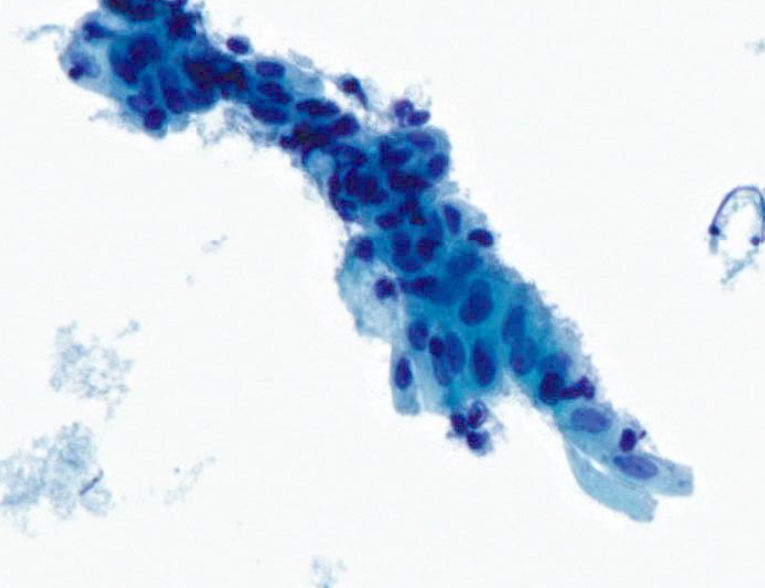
Gynecologic cytology (Pap test).
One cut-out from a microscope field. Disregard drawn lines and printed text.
The finding here is parabasal cell(s).